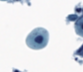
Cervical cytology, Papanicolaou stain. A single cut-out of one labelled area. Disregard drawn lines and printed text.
This shows squamous metaplasia.